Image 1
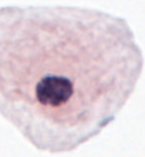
Papanicolaou-stained cervical cytology.
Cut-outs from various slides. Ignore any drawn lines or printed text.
{"finding": "superficial squamous cell(s)", "category": "normal cellular component"}
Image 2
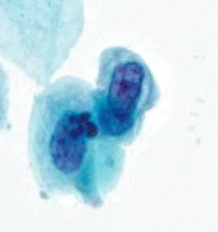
{"finding": "LSIL", "category": "epithelial cell abnormality, squamous"}
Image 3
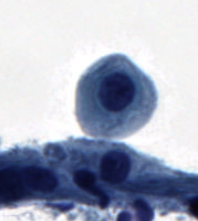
{"finding": "parabasal cell(s)", "category": "normal cellular component"}